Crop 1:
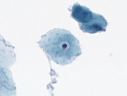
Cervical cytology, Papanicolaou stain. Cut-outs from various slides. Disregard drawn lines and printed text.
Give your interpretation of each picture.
Squamous cell(s) with a perinuclear halo.
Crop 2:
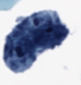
Seen here: shift in flora suggestive of bacterial vaginosis (category: organism).
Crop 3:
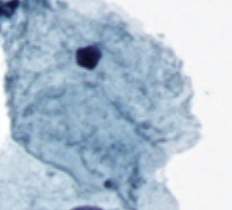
Seen here: superficial squamous cell(s) (category: normal cellular component).
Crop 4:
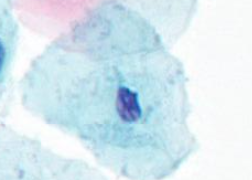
Seen here: superficial squamous cell(s) (category: normal cellular component).